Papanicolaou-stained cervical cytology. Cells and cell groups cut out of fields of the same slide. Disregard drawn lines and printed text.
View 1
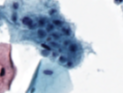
Seen here: Trichomonas vaginalis (category: organism).
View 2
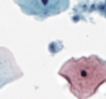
The finding here is Trichomonas vaginalis.
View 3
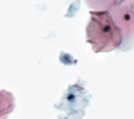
Read as Trichomonas vaginalis.
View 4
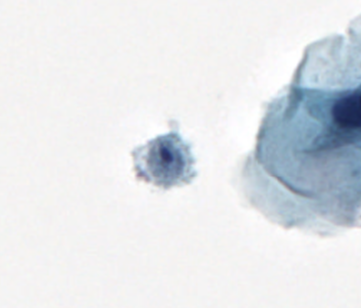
Trichomonas vaginalis.